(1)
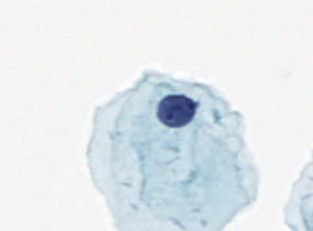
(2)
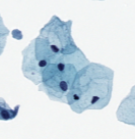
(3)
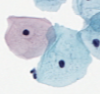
Papanicolaou-stained cervical cytology.
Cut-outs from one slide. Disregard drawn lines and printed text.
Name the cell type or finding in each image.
Image 1: intermediate squamous cell(s)
Image 2: intermediate squamous cell(s)
Image 3: superficial squamous cell(s)